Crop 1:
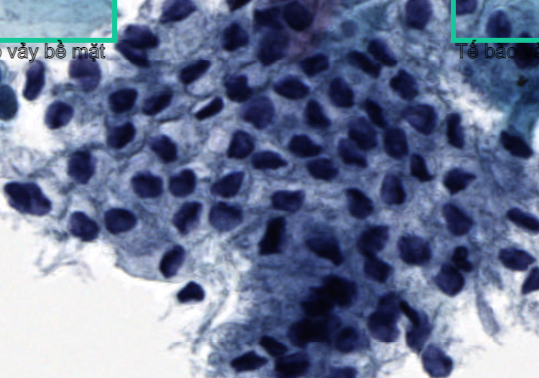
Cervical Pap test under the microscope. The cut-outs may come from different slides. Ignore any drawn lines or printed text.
Endocervical cell(s).
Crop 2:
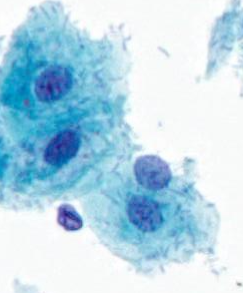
Seen here: intermediate squamous cell(s) (category: normal cellular component).